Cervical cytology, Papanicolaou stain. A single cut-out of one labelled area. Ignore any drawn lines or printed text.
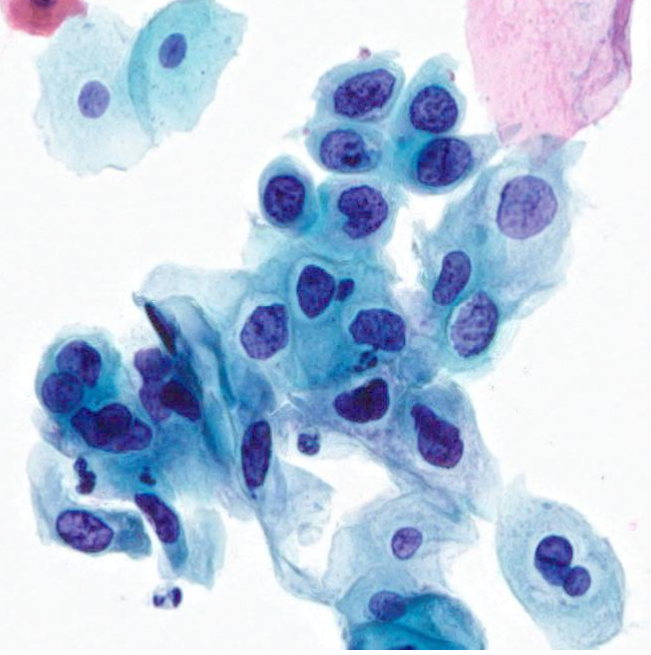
The finding here is HSIL.